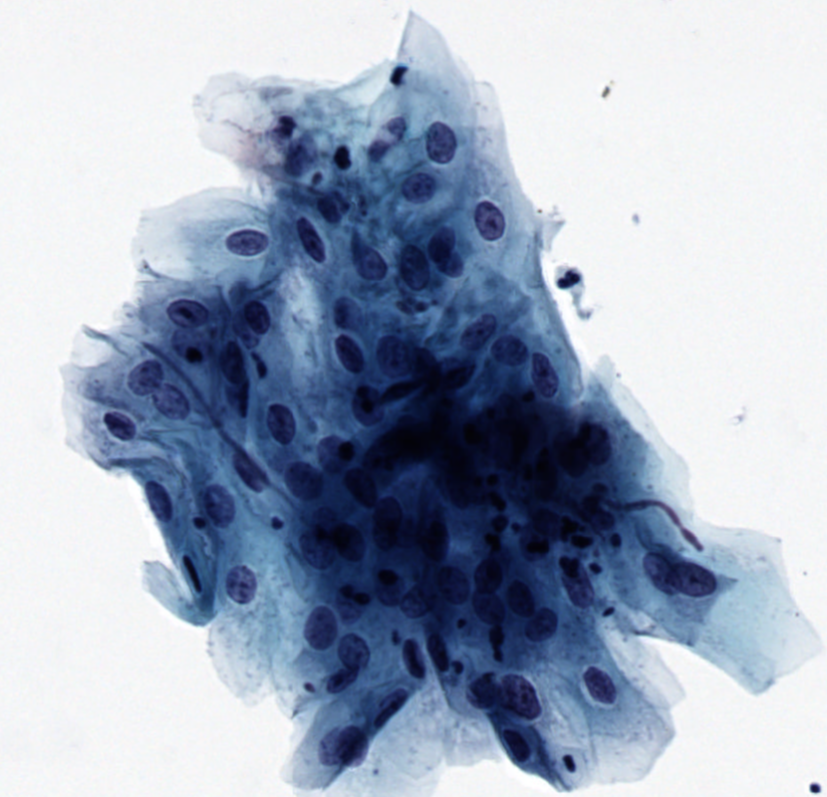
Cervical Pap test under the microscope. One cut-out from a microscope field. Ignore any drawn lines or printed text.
Finding: Candida spp.
Category: organism